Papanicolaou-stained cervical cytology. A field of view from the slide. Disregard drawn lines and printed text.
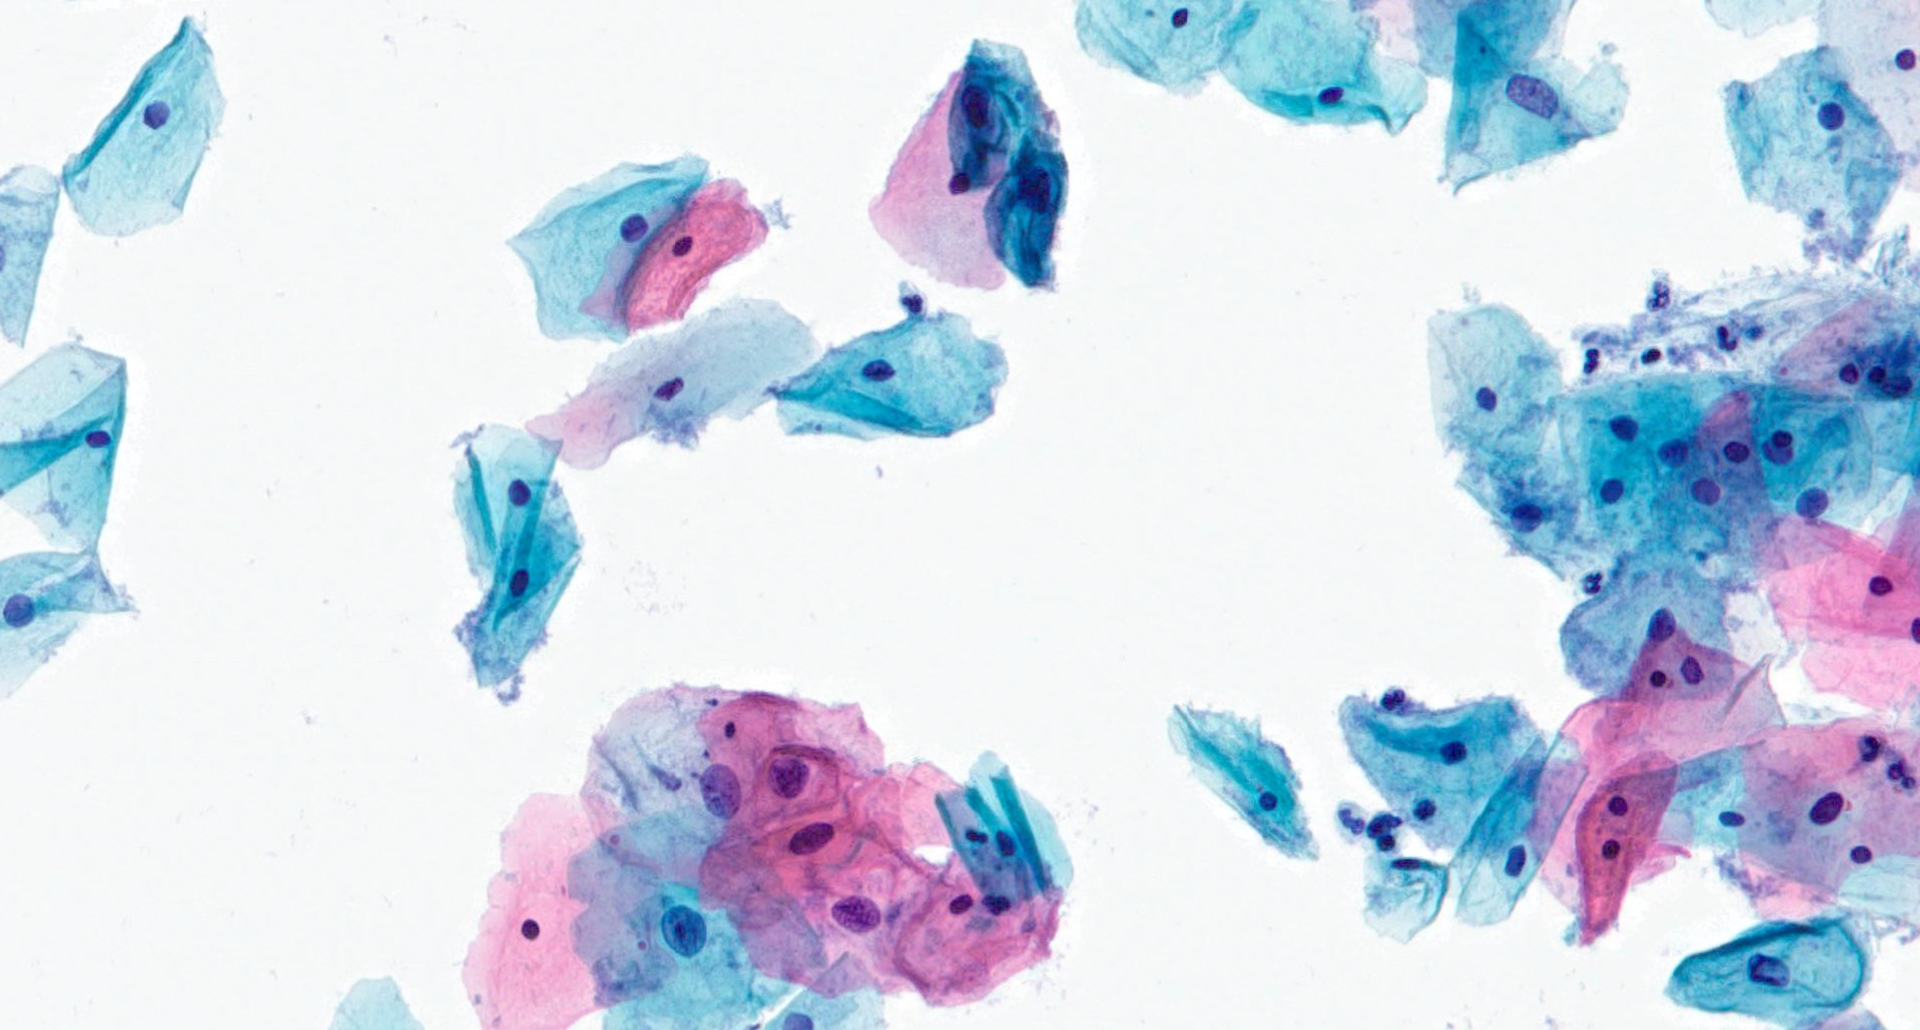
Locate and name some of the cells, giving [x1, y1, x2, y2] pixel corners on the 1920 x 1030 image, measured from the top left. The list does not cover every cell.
Intermediate squamous cell(s) at [45, 6, 262, 245]
Superficial squamous cell(s) at [363, 277, 1065, 699]
Superficial squamous cell(s) at [458, 137, 747, 349]
ASC-US at [880, 27, 1135, 329]
Superficial squamous cell(s) at [1126, 559, 1581, 936]
ASC-US at [1660, 873, 1879, 1030]